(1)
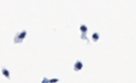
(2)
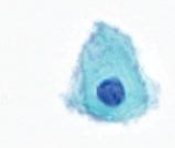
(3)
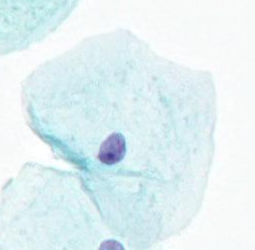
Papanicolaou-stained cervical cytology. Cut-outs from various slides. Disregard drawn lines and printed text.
Image 1: neutrophil(s)
Image 2: atypical squamous cells of undetermined significance (ASC-US)
Image 3: intermediate squamous cell(s)